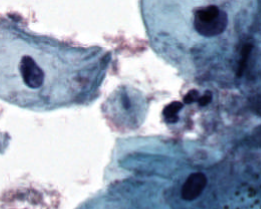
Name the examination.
Pap test, light microscopy.
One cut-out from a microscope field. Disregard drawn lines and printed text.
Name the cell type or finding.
The finding here is Trichomonas vaginalis.